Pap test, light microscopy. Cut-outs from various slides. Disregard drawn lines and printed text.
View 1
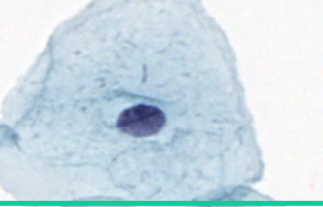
{"finding": "intermediate squamous cell(s)", "category": "normal cellular component"}
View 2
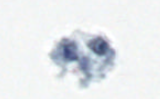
{"finding": "Trichomonas vaginalis", "category": "organism"}
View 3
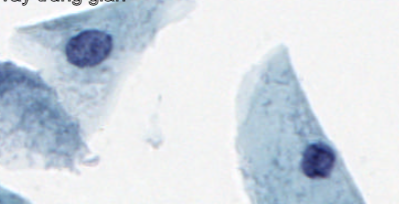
{"finding": "intermediate squamous cell(s)", "category": "normal cellular component"}
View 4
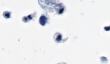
{"finding": "neutrophil(s)"}
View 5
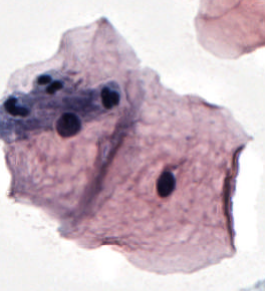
{"finding": "superficial squamous cell(s)", "category": "normal cellular component"}
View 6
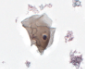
{"finding": "squamous cell(s) with a perinuclear halo"}